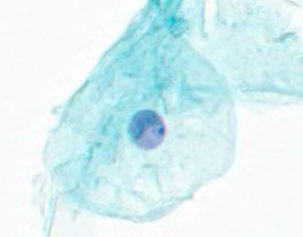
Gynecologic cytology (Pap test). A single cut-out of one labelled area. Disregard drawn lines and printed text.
Seen here: intermediate squamous cell(s) (category: normal cellular component).